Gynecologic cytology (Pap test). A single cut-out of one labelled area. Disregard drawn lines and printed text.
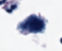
Interpretation: Actinomyces spp.